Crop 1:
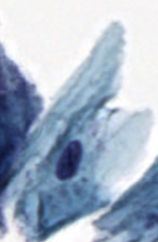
Gynecologic cytology (Pap test).
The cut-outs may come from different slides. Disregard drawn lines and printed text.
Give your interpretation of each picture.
This shows intermediate squamous cell(s).
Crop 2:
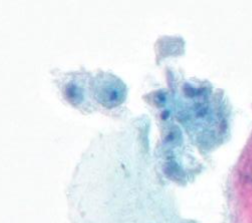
Read as Trichomonas vaginalis.
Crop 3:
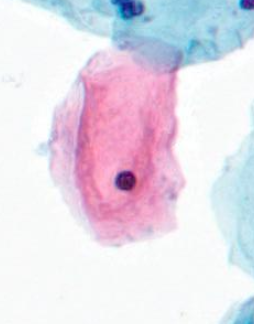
Superficial squamous cell(s).